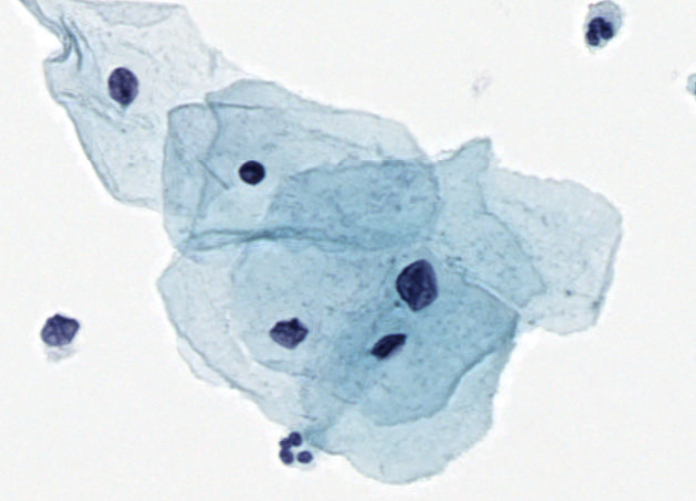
Cervical cytology, Papanicolaou stain.
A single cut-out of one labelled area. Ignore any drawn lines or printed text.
Read as intermediate squamous cell(s).